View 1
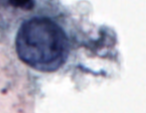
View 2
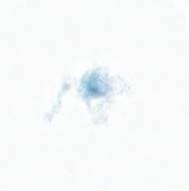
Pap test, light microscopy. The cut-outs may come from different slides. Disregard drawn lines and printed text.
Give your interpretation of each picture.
View 1: endometrial cells
View 2: Trichomonas vaginalis